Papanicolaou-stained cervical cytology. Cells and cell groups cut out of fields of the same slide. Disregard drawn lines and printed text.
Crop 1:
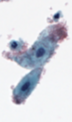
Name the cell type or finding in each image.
The finding here is parabasal cell(s).
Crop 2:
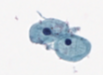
Interpretation: intermediate squamous cell(s).
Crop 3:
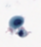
Read as basal cell(s).
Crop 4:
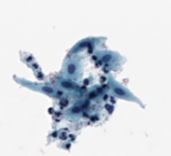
This shows squamous metaplasia.
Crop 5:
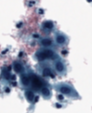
Seen here: parabasal cell(s) (category: normal cellular component).
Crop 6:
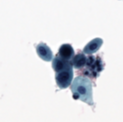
Read as parabasal cell(s).
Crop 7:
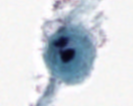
Read as parabasal cell(s).
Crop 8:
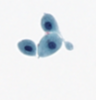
Interpretation: parabasal cell(s).